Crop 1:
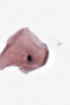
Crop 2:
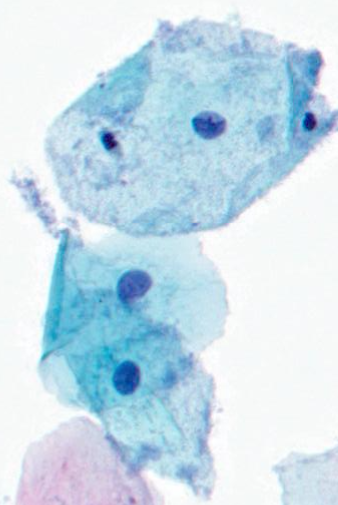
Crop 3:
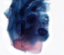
Cervical cytology, Papanicolaou stain.
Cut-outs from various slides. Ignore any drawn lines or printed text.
Crop 1: superficial squamous cell(s)
Crop 2: intermediate squamous cell(s)
Crop 3: LSIL